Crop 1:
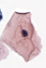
Gynecologic cytology (Pap test).
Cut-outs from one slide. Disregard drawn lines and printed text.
{"finding": "superficial squamous cell(s)", "category": "normal cellular component"}
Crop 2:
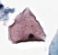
{"finding": "superficial squamous cell(s)", "category": "normal cellular component"}
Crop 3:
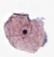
{"finding": "superficial squamous cell(s)", "category": "normal cellular component"}
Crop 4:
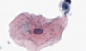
{"finding": "superficial squamous cell(s)", "category": "normal cellular component"}
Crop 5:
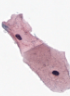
{"finding": "superficial squamous cell(s)", "category": "normal cellular component"}